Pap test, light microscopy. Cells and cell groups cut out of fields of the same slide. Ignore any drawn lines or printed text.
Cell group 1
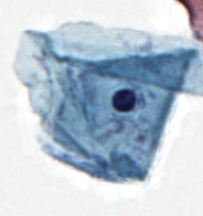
{"finding": "superficial squamous cell(s)", "category": "normal cellular component"}
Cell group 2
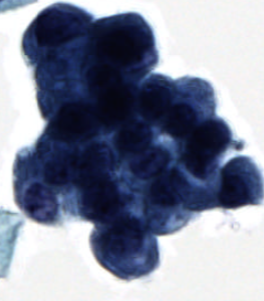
{"finding": "parabasal cell(s)", "category": "normal cellular component"}
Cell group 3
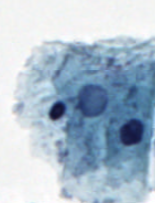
{"finding": "intermediate squamous cell(s)", "category": "normal cellular component"}
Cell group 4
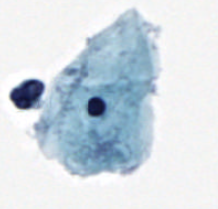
{"finding": "superficial squamous cell(s)", "category": "normal cellular component"}
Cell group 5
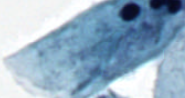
{"finding": "superficial squamous cell(s)", "category": "normal cellular component"}